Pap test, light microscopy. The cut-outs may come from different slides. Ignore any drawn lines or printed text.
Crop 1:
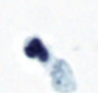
This shows polymorphonuclear neutrophil(s).
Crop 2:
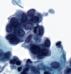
HSIL.
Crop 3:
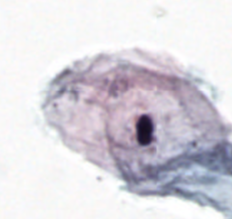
Seen here: superficial squamous cell(s) (category: normal cellular component).
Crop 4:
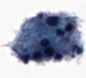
Interpretation: Gardnerella vaginalis.